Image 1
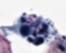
Papanicolaou-stained cervical cytology.
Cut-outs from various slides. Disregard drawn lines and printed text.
Seen here: atypical squamous cells, cannot exclude HSIL (ASC-H) (category: epithelial cell abnormality, squamous).
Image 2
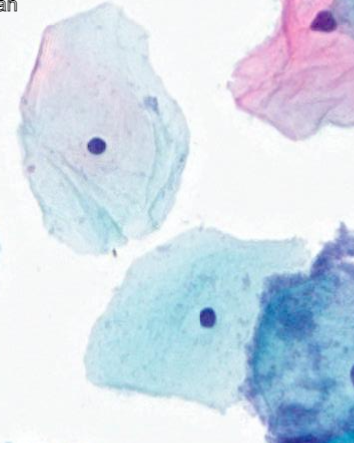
Superficial squamous cell(s). Category: normal cellular component.
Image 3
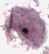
This shows superficial squamous cell(s).
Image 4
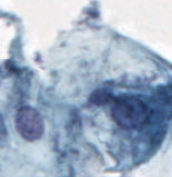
Intermediate squamous cell(s). Category: normal cellular component.
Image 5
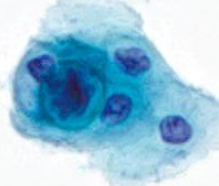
This shows atypical squamous cells of undetermined significance (ASC-US).